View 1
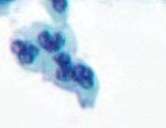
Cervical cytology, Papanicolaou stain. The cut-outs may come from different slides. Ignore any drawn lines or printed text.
{"finding": "neutrophil(s)"}
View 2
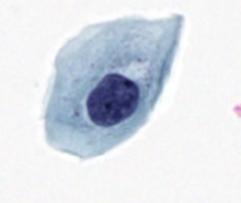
{"finding": "LSIL", "category": "epithelial cell abnormality, squamous"}
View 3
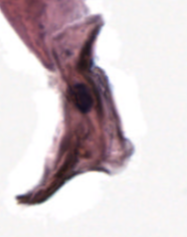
{"finding": "superficial squamous cell(s)", "category": "normal cellular component"}
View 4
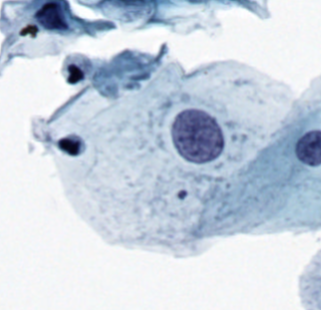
{"finding": "ASC-US", "category": "epithelial cell abnormality, squamous"}
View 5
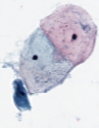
{"finding": "superficial squamous cell(s)", "category": "normal cellular component"}
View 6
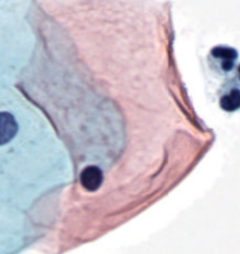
{"finding": "superficial squamous cell(s)", "category": "normal cellular component"}
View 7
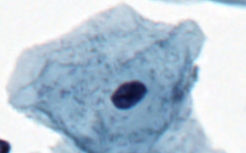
{"finding": "superficial squamous cell(s)", "category": "normal cellular component"}
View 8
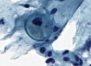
{"finding": "parabasal cell(s)", "category": "normal cellular component"}